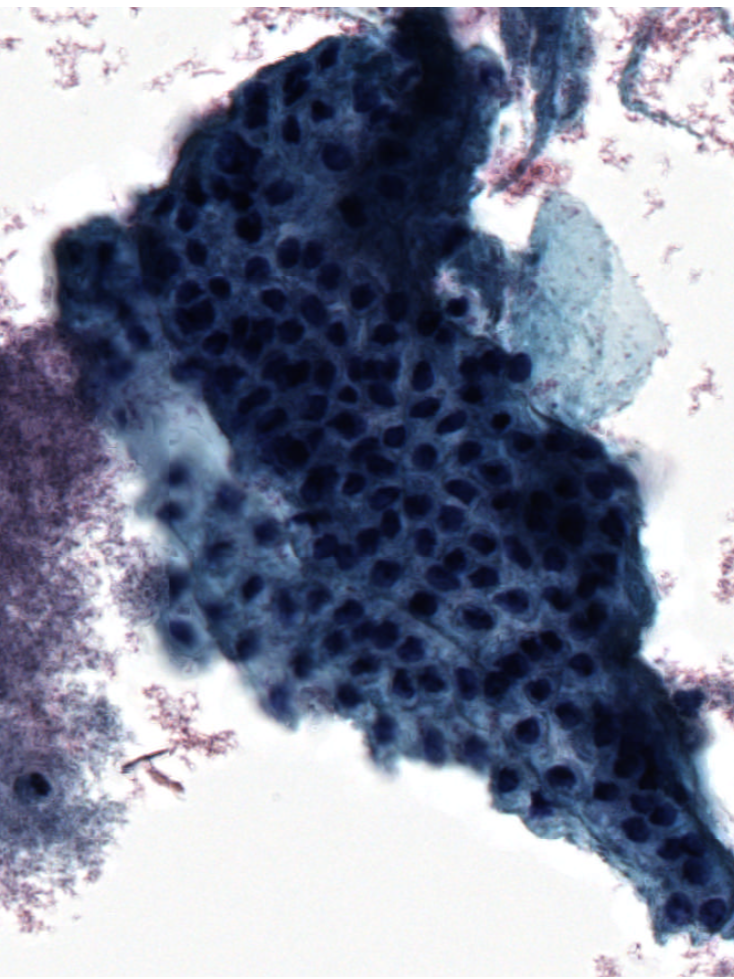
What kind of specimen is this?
Pap test, light microscopy.
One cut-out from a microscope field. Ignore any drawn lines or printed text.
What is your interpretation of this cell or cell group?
Endocervical glandular cell(s).